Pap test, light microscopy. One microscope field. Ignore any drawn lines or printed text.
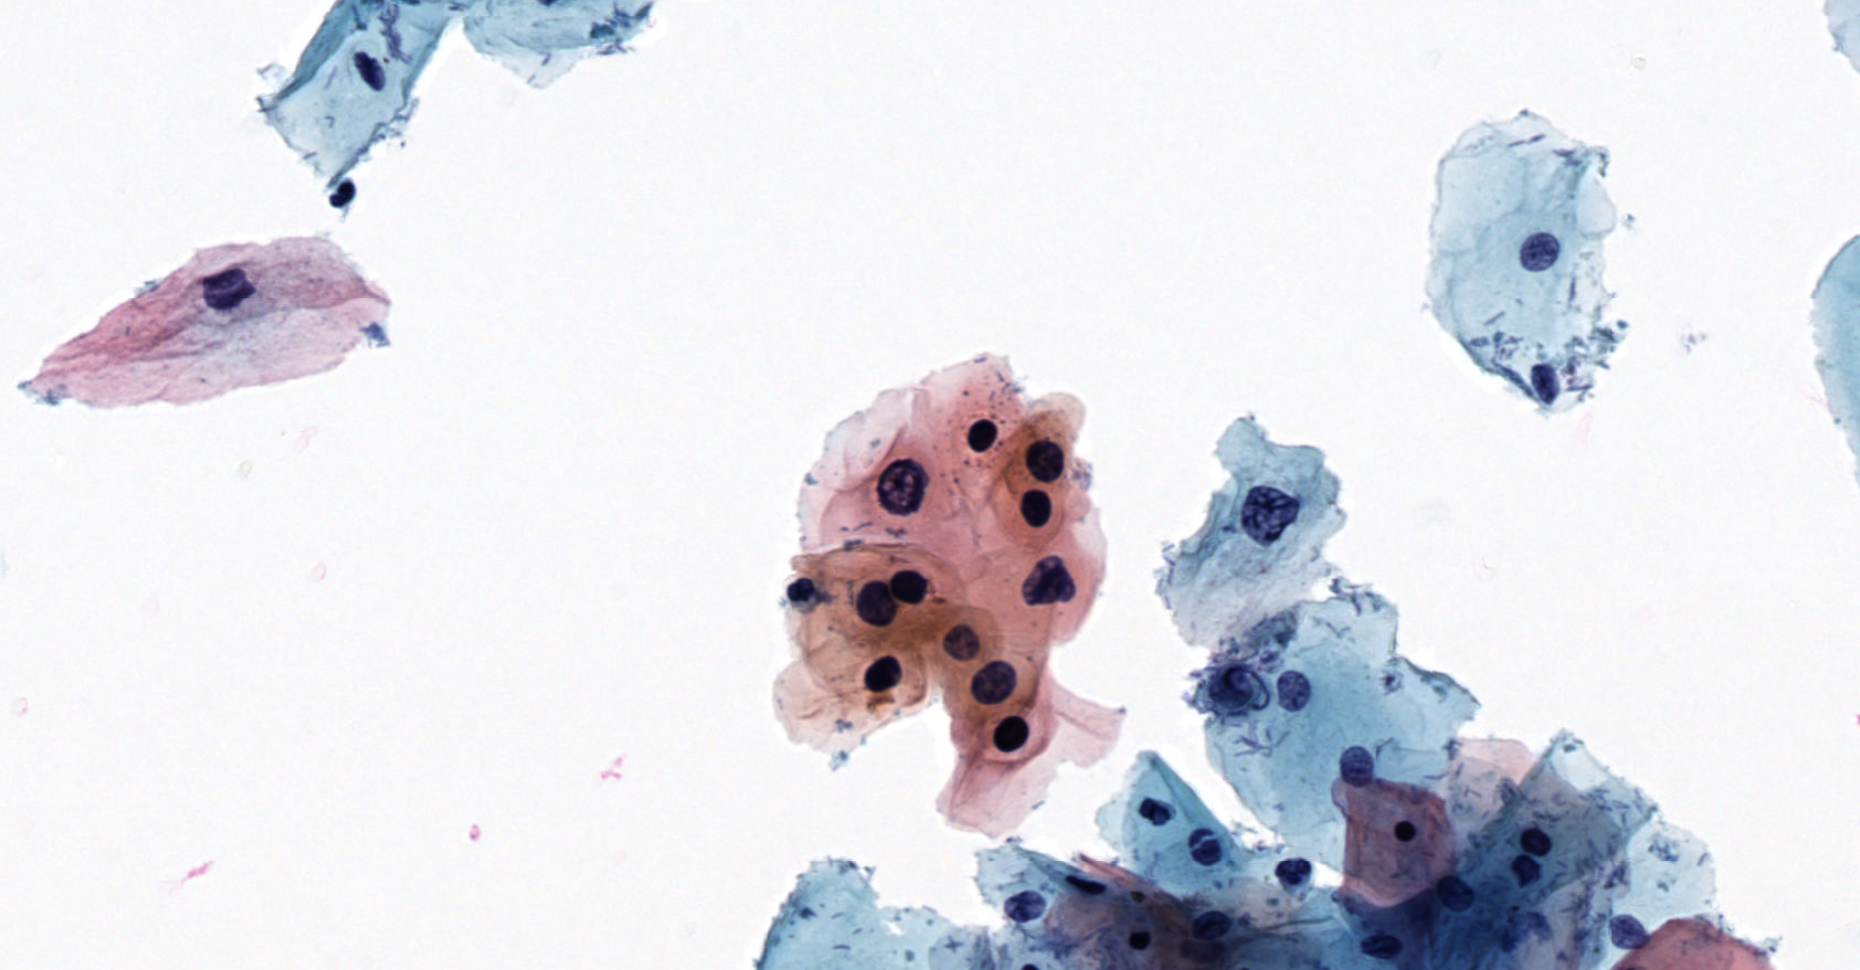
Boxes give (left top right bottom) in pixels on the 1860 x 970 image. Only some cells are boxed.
- (210 0 592 209): superficial squamous cell(s)
- (1416 101 1676 425): intermediate squamous cell(s)